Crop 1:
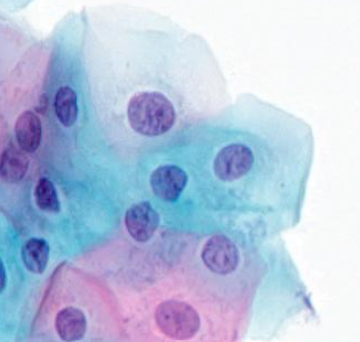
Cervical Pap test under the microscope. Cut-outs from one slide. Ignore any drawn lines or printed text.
Finding: ASC-US
Category: epithelial cell abnormality, squamous
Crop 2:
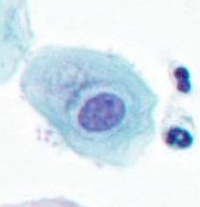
Finding: atypical squamous cells, cannot exclude HSIL (ASC-H)
Category: epithelial cell abnormality, squamous
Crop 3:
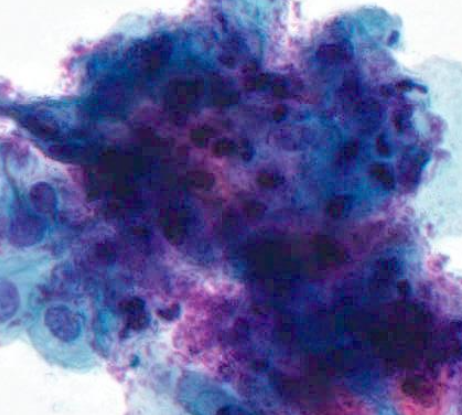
Finding: Gardnerella vaginalis
Category: organism
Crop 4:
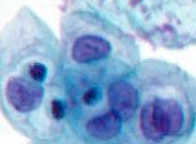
Finding: ASC-US
Category: epithelial cell abnormality, squamous
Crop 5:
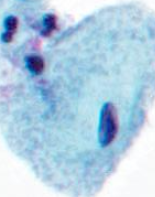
Finding: superficial squamous cell(s)
Category: normal cellular component
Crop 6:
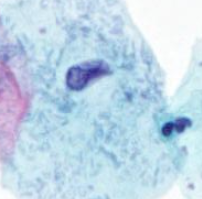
Finding: Gardnerella vaginalis
Category: organism
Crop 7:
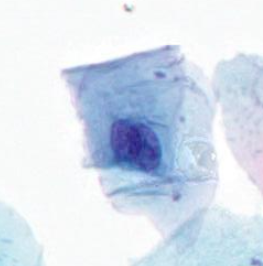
Finding: low-grade squamous intraepithelial lesion (LSIL)
Category: epithelial cell abnormality, squamous
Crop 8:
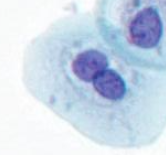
Finding: atypical squamous cells, cannot exclude HSIL (ASC-H)
Category: epithelial cell abnormality, squamous